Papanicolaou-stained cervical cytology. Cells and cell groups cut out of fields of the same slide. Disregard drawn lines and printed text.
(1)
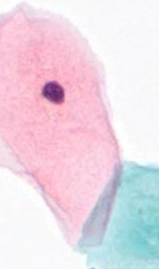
Superficial squamous cell(s).
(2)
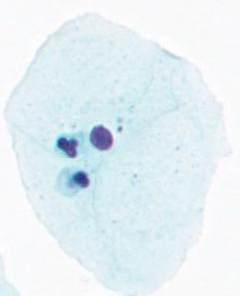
Superficial squamous cell(s). Category: normal cellular component.